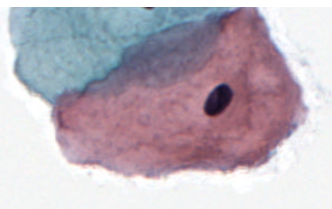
Cervical cytology, Papanicolaou stain.
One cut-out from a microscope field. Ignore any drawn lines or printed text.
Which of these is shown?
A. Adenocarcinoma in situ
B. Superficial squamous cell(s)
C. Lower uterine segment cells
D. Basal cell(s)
B. Superficial squamous cell(s)